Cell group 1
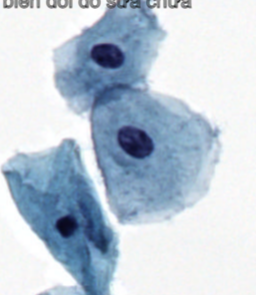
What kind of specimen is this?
Cervical cytology, Papanicolaou stain.
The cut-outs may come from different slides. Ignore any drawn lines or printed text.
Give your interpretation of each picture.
Intermediate squamous cell(s). Category: normal cellular component.
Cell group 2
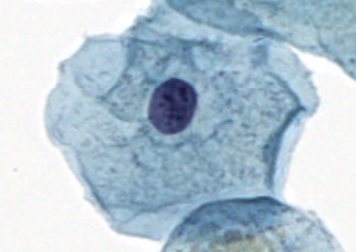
Intermediate squamous cell(s).
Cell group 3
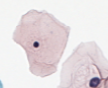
This shows superficial squamous cell(s).
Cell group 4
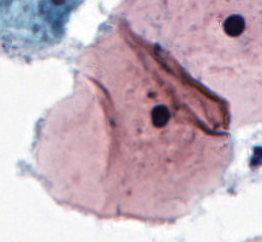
The finding here is superficial squamous cell(s).
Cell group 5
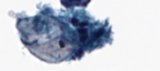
Seen here: Gardnerella vaginalis (shift in flora suggestive of bacterial vaginosis) (category: organism).